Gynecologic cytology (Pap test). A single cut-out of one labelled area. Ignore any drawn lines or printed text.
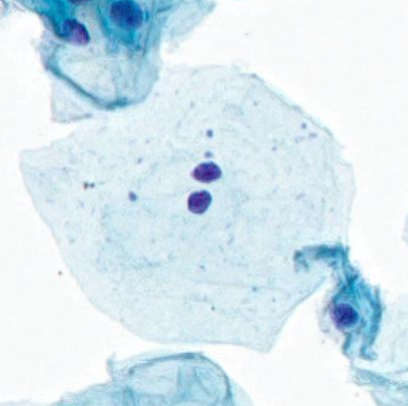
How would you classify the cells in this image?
Read as superficial squamous cell(s).